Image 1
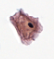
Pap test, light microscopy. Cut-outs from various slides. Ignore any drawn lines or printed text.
Superficial squamous cell(s).
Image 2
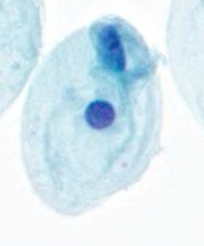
Intermediate squamous cell(s).
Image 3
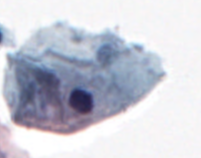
Interpretation: superficial squamous cell(s).
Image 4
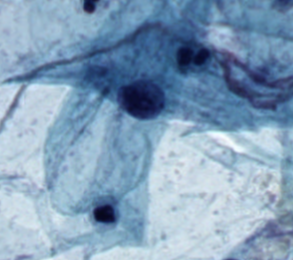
Intermediate squamous cell(s). Category: normal cellular component.
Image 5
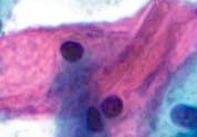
Read as superficial squamous cell(s).
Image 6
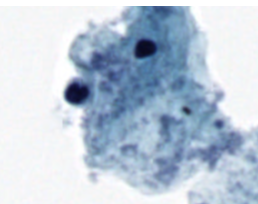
This shows shift in flora suggestive of bacterial vaginosis.